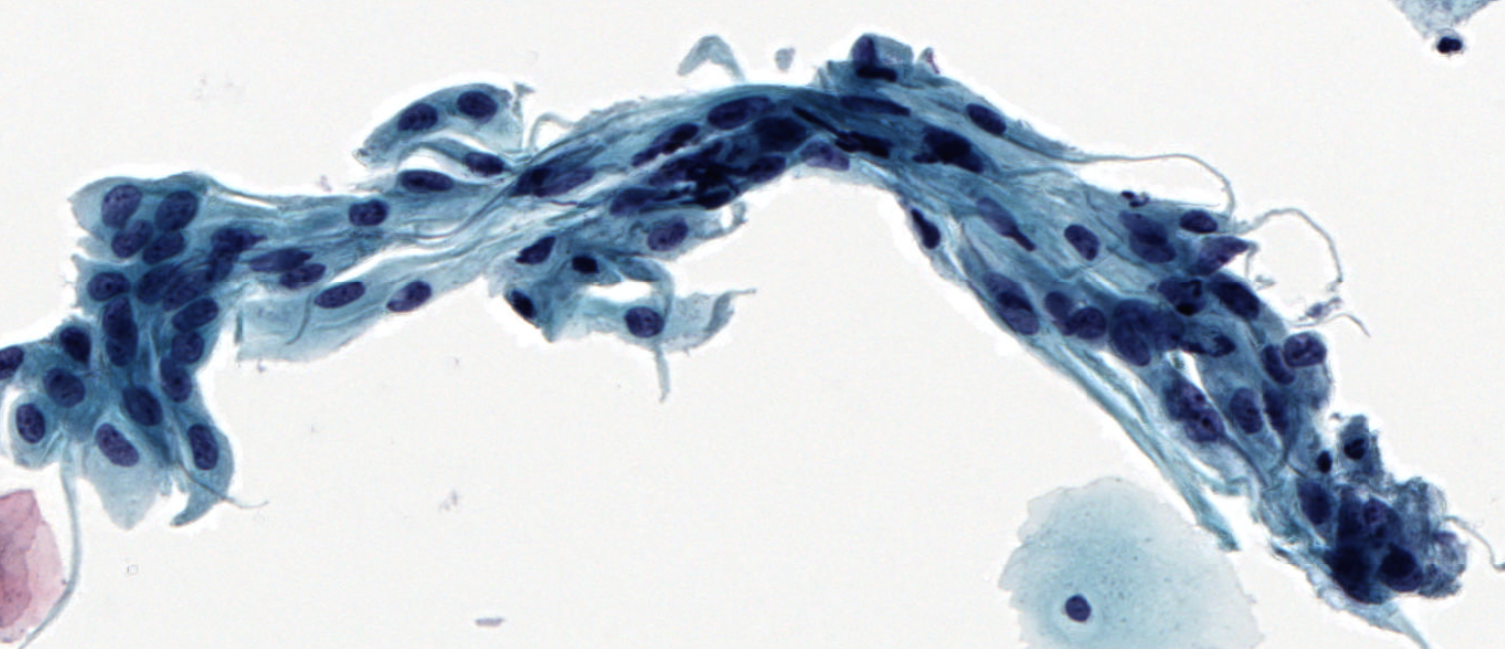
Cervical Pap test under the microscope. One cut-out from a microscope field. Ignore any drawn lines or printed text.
{"finding": "endocervical cell(s)", "category": "normal cellular component"}